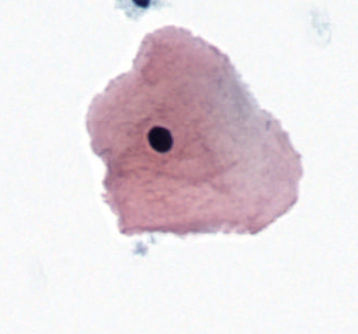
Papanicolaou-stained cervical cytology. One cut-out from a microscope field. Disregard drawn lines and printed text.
Interpretation: superficial squamous cell(s).